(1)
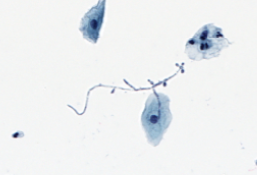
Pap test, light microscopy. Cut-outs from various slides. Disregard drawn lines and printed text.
{"finding": "Candida spp.", "category": "organism"}
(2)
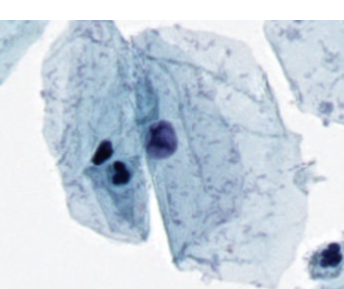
{"finding": "intermediate squamous cell(s)", "category": "normal cellular component"}